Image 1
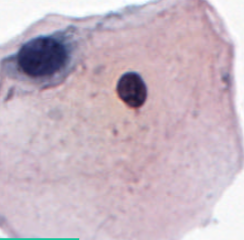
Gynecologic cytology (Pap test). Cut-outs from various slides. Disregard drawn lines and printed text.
This shows superficial squamous cell(s).
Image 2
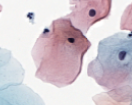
Superficial squamous cell(s). Category: normal cellular component.
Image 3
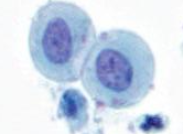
Seen here: squamous metaplasia (category: non-neoplastic finding).
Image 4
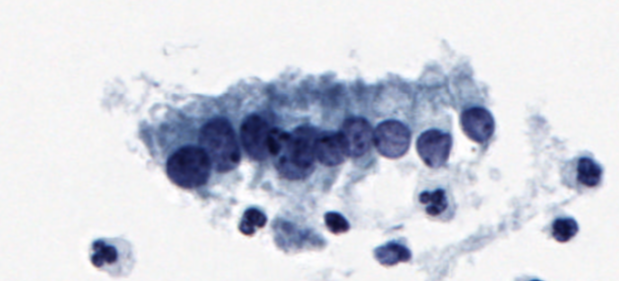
Read as endocervical cell(s).
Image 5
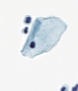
Interpretation: intermediate squamous cell(s).
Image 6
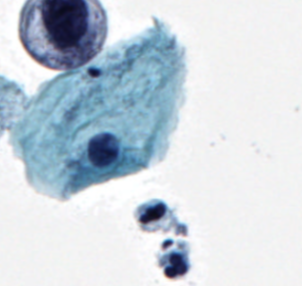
Interpretation: intermediate squamous cell(s).